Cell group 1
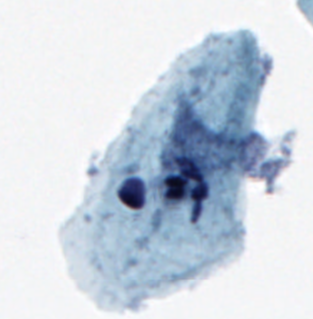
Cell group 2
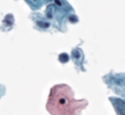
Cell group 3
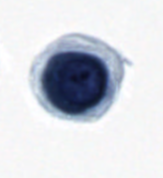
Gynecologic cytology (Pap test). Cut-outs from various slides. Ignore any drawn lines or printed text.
Cell group 1: intermediate squamous cell(s)
Cell group 2: Trichomonas vaginalis
Cell group 3: ASC-H